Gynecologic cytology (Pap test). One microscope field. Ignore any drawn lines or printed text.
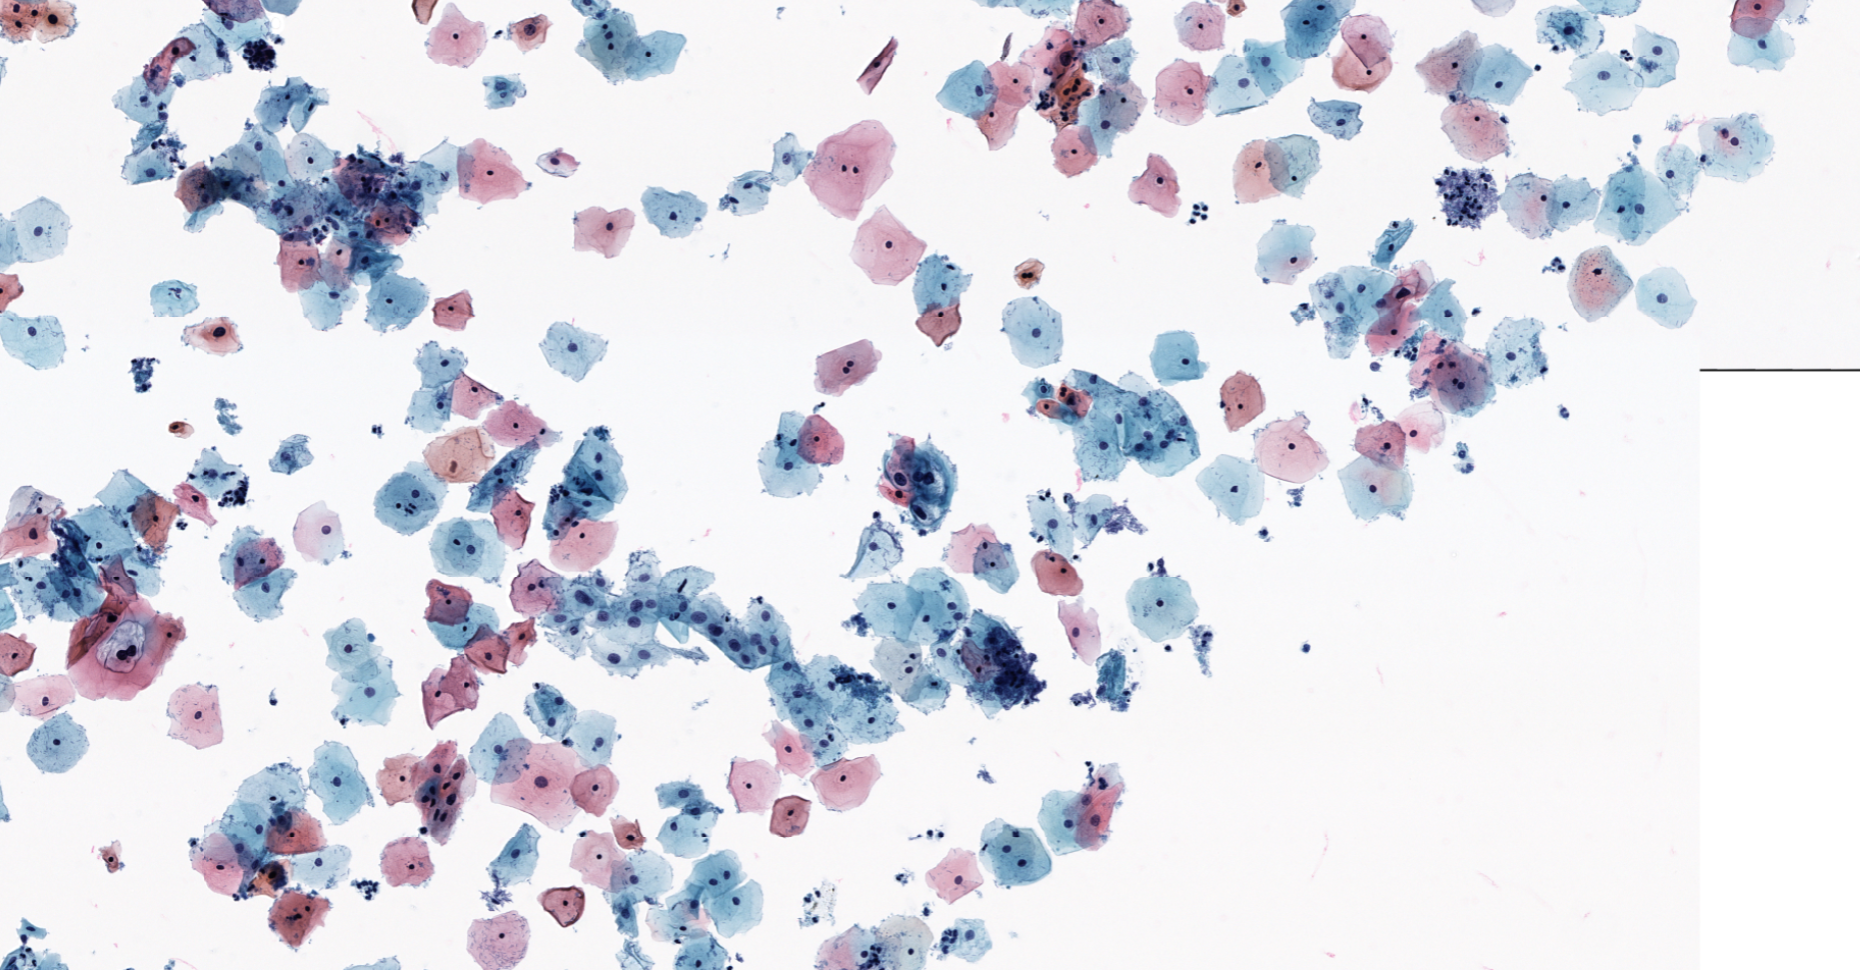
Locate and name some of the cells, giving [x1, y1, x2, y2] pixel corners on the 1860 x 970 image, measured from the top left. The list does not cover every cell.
1. Low-grade squamous intraepithelial lesion (LSIL): [48, 563, 210, 727]
2. Low-grade squamous intraepithelial lesion (LSIL): [863, 427, 986, 545]